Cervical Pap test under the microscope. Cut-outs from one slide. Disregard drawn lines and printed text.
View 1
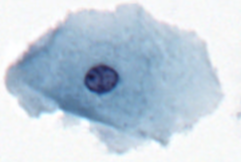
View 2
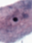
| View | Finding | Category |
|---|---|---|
| 1 | intermediate squamous cell(s) | normal cellular component |
| 2 | superficial squamous cell(s) | normal cellular component |